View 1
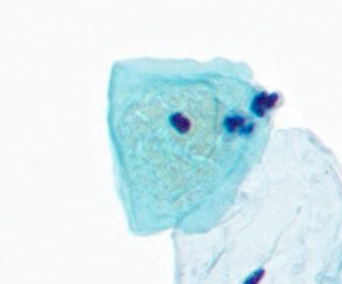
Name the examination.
Papanicolaou-stained cervical cytology.
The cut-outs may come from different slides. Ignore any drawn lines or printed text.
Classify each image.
This shows superficial squamous cell(s).
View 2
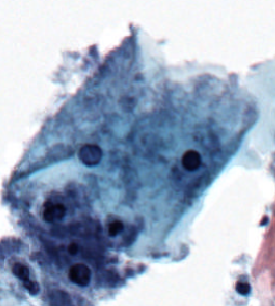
This shows Gardnerella vaginalis (shift in flora suggestive of bacterial vaginosis).
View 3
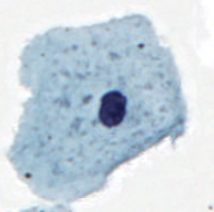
Interpretation: intermediate squamous cell(s).
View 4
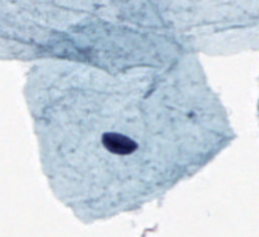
Interpretation: superficial squamous cell(s).
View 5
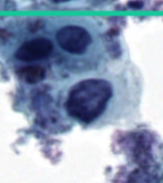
Seen here: HSIL (category: epithelial cell abnormality, squamous).
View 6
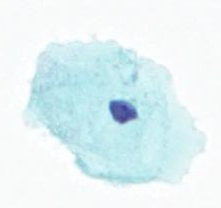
Read as intermediate squamous cell(s).
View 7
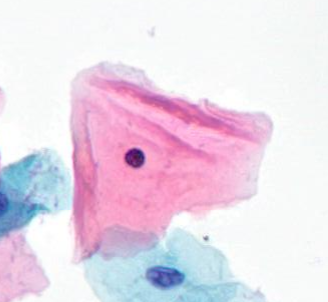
Seen here: superficial squamous cell(s) (category: normal cellular component).
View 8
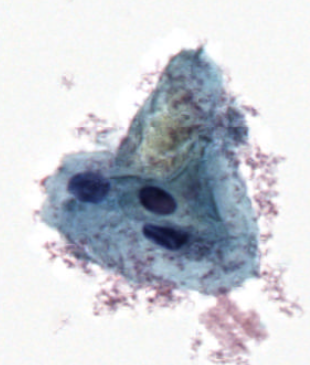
Interpretation: intermediate squamous cell(s).